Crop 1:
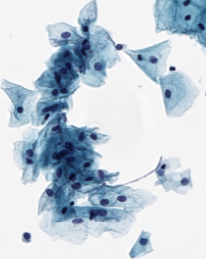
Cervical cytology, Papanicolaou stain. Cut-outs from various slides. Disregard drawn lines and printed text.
Finding: fungal organisms morphologically consistent with Candida spp.
Category: organism
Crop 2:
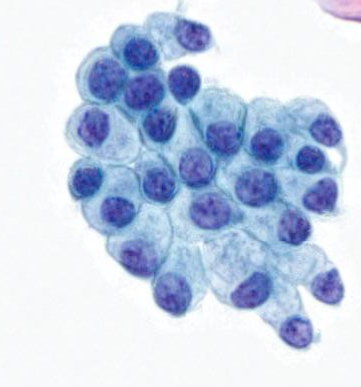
Finding: endocervical glandular cell(s)
Category: normal cellular component
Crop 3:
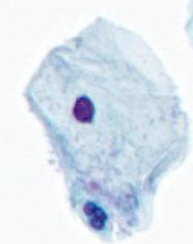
Finding: superficial squamous cell(s)
Category: normal cellular component
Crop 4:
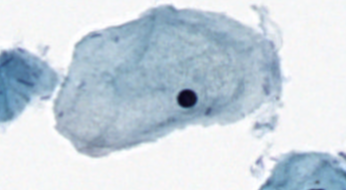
Finding: superficial squamous cell(s)
Category: normal cellular component
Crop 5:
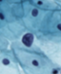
Finding: atypical squamous cells of undetermined significance (ASC-US)
Category: epithelial cell abnormality, squamous